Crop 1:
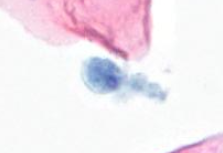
Cervical cytology, Papanicolaou stain.
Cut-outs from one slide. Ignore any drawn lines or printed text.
Trichomonas vaginalis. Category: organism.
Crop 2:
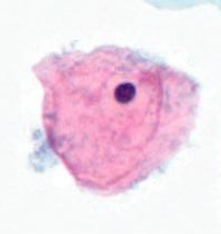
This shows superficial squamous cell(s).
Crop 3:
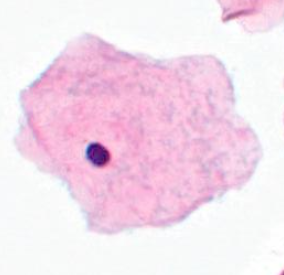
The finding here is superficial squamous cell(s).
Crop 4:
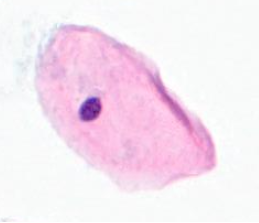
Superficial squamous cell(s).
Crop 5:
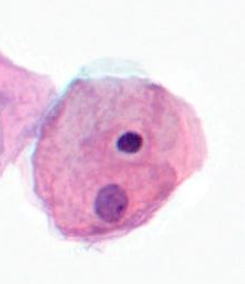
This shows squamous cell(s) with a perinuclear halo.